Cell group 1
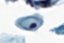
Cervical Pap test under the microscope.
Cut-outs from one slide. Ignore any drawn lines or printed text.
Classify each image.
Interpretation: ASC-US.
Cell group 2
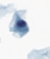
Read as squamous metaplasia.
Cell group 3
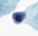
The finding here is squamous metaplasia.
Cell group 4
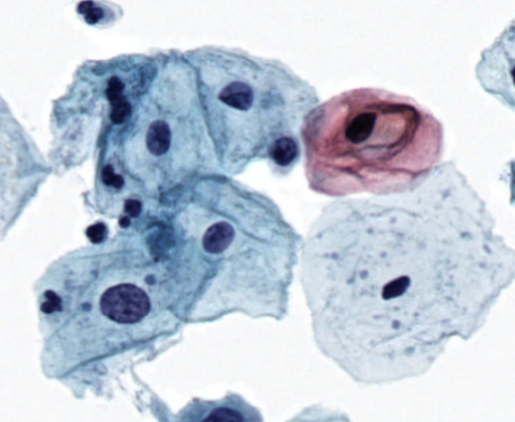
This shows ASC-US.
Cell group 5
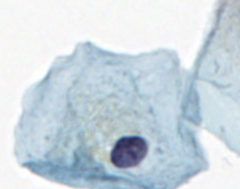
This shows intermediate squamous cell(s).